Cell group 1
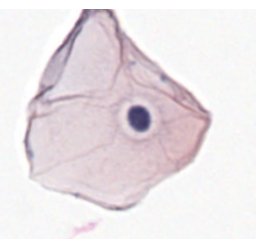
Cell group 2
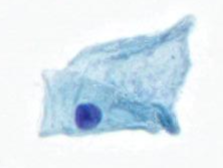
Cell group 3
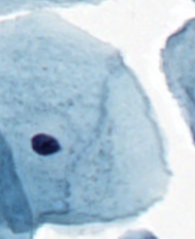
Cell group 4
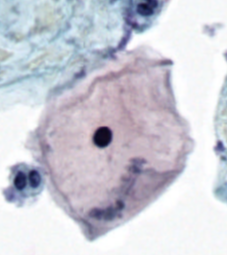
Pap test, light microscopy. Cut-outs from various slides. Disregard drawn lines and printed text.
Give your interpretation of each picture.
Cell group 1: superficial squamous cell(s)
Cell group 2: intermediate squamous cell(s)
Cell group 3: intermediate squamous cell(s)
Cell group 4: superficial squamous cell(s)